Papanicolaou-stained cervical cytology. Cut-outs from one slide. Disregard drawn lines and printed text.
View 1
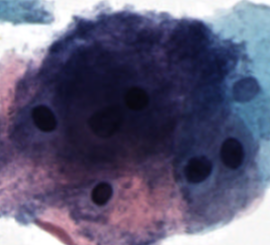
Finding: Gardnerella vaginalis
Category: organism
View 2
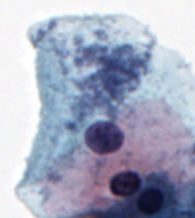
Finding: intermediate squamous cell(s)
Category: normal cellular component
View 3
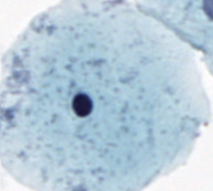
Finding: superficial squamous cell(s)
Category: normal cellular component
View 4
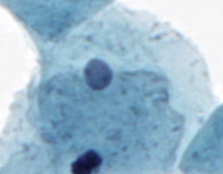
Finding: intermediate squamous cell(s)
Category: normal cellular component
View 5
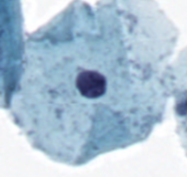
Finding: intermediate squamous cell(s)
Category: normal cellular component